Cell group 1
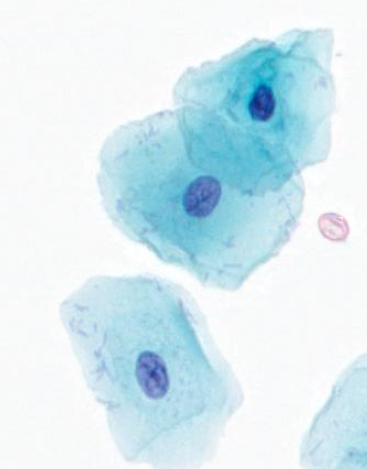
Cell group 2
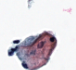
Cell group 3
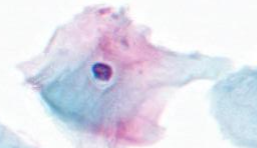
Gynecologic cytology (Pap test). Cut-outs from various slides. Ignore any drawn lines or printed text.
Cell group 1: intermediate squamous cell(s)
Cell group 2: keratotic change
Cell group 3: superficial squamous cell(s)